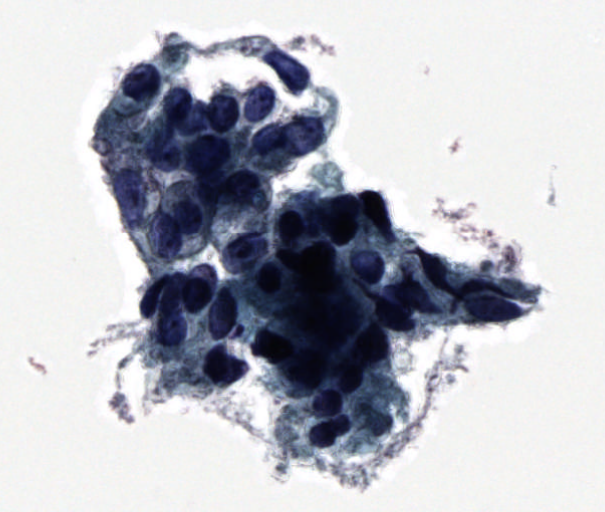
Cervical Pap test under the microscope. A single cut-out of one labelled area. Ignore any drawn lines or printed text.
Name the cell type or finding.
Read as high-grade squamous intraepithelial lesion (HSIL).